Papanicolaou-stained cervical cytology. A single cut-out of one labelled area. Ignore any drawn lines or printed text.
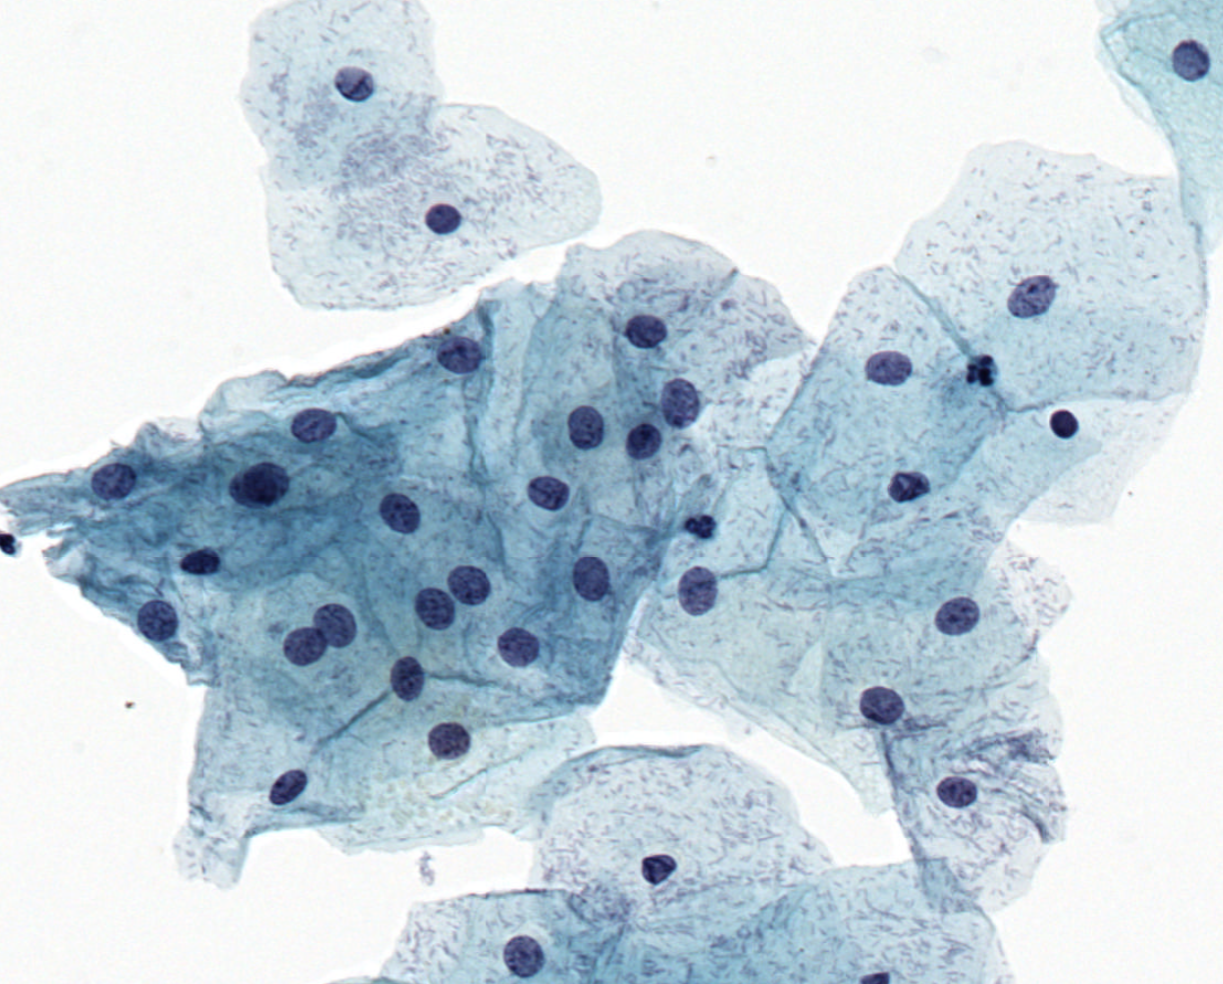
{"finding": "intermediate squamous cell(s)", "category": "normal cellular component"}